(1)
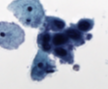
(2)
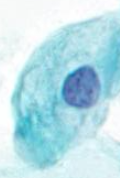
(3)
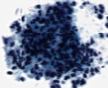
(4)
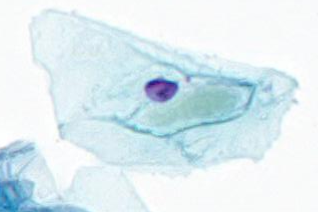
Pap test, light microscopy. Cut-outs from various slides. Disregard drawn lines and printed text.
Image 1: ASC-H
Image 2: intermediate squamous cell(s)
Image 3: polymorphonuclear neutrophil(s)
Image 4: superficial squamous cell(s)